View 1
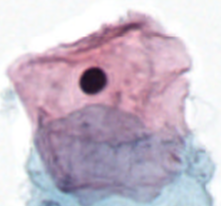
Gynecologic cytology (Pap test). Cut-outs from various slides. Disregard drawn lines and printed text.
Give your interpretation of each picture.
This shows superficial squamous cell(s).
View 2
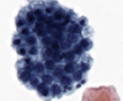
Endocervical glandular cell(s).
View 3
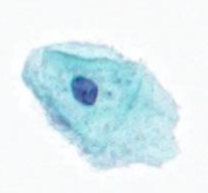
Intermediate squamous cell(s).
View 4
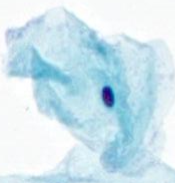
Seen here: intermediate squamous cell(s) (category: normal cellular component).
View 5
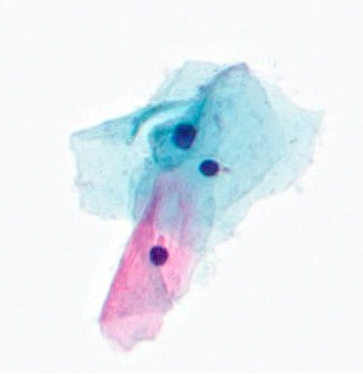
Superficial squamous cell(s). Category: normal cellular component.
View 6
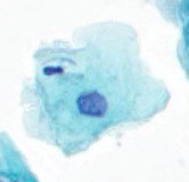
Intermediate squamous cell(s). Category: normal cellular component.
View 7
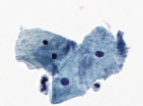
Interpretation: Gardnerella vaginalis (shift in flora suggestive of bacterial vaginosis).
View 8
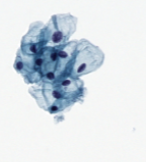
The finding here is intermediate squamous cell(s).